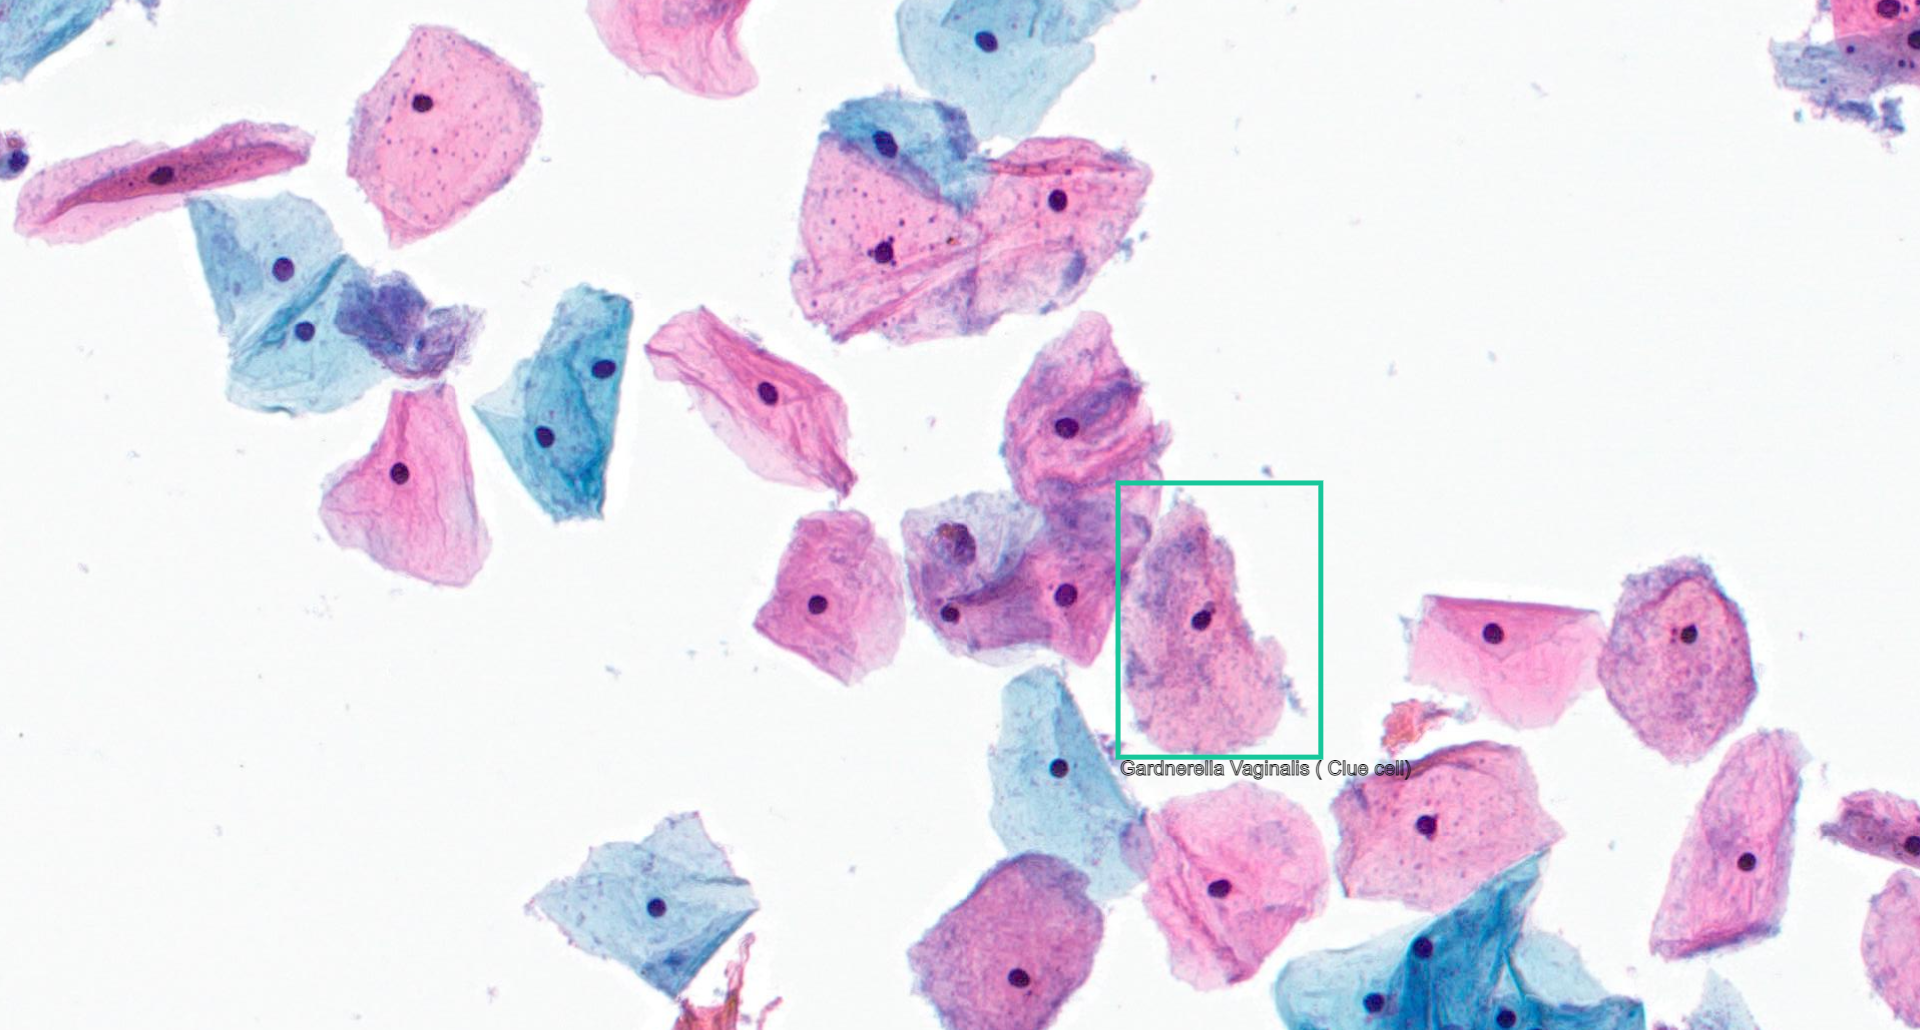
Gynecologic cytology (Pap test).
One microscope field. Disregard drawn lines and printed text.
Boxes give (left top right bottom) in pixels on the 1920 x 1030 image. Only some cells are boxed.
- (294 369 523 601): superficial squamous cell(s)
- (317 3 575 274): superficial squamous cell(s)
- (503 757 794 1020): superficial squamous cell(s)
- (727 481 923 712): superficial squamous cell(s)
- (1118 483 1321 757): shift in flora suggestive of bacterial vaginosis